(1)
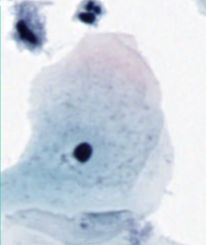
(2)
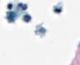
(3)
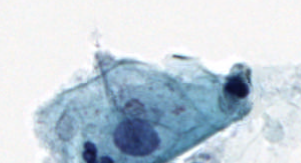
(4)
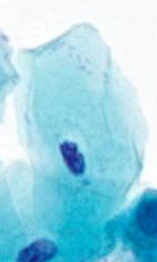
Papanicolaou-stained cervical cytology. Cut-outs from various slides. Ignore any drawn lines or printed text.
Image 1: superficial squamous cell(s)
Image 2: Trichomonas vaginalis
Image 3: intermediate squamous cell(s)
Image 4: superficial squamous cell(s)